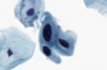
Gynecologic cytology (Pap test).
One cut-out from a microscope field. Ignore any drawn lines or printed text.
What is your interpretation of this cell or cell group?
Atypical squamous cells, cannot exclude HSIL (ASC-H). Category: epithelial cell abnormality, squamous.